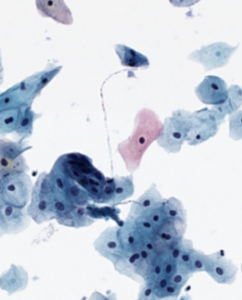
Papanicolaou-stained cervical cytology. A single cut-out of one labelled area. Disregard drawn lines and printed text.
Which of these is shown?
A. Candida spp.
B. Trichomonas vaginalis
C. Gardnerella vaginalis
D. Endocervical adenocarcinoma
A. Candida spp.